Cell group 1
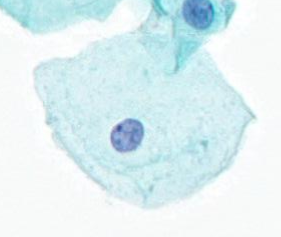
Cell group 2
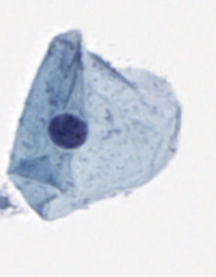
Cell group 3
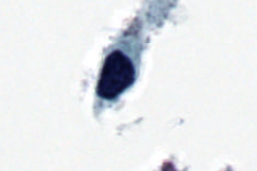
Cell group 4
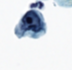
Cervical Pap test under the microscope.
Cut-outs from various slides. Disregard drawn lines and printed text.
{"cell_group_1": "intermediate squamous cell(s)", "cell_group_2": "intermediate squamous cell(s)", "cell_group_3": "HSIL", "cell_group_4": "LSIL"}